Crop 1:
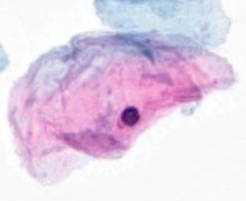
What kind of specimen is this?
Papanicolaou-stained cervical cytology.
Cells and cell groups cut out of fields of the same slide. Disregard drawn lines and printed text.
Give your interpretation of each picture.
Interpretation: superficial squamous cell(s).
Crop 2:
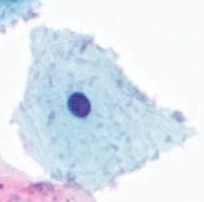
Superficial squamous cell(s). Category: normal cellular component.
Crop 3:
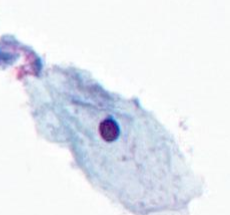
Superficial squamous cell(s). Category: normal cellular component.
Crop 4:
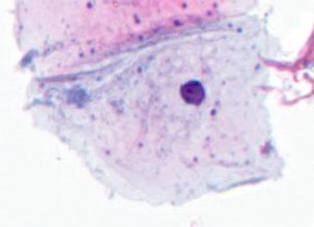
Seen here: intermediate squamous cell(s) (category: normal cellular component).